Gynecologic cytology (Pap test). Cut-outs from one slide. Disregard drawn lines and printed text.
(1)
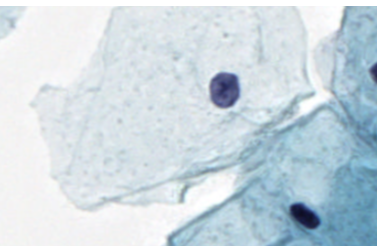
Finding: superficial squamous cell(s)
Category: normal cellular component
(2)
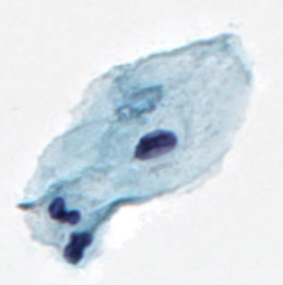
Finding: intermediate squamous cell(s)
Category: normal cellular component
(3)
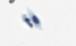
Finding: endocervical glandular cell(s)
Category: normal cellular component
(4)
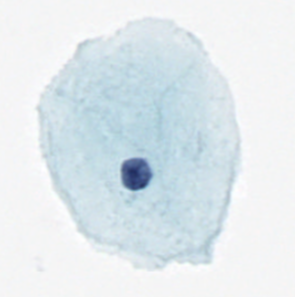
Finding: intermediate squamous cell(s)
Category: normal cellular component
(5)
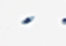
Finding: endocervical glandular cell(s)
Category: normal cellular component
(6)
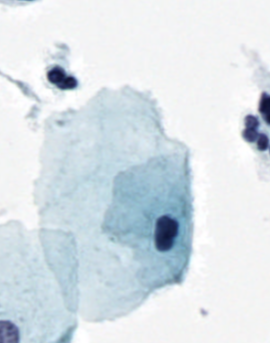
Finding: superficial squamous cell(s)
Category: normal cellular component
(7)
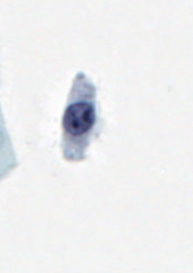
Finding: endocervical glandular cell(s)
Category: normal cellular component
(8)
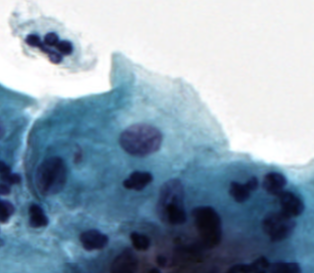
Finding: intermediate squamous cell(s)
Category: normal cellular component